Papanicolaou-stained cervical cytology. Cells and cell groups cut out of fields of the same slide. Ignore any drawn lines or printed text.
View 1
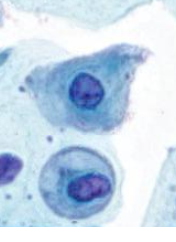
Finding: squamous metaplasia
Category: non-neoplastic finding
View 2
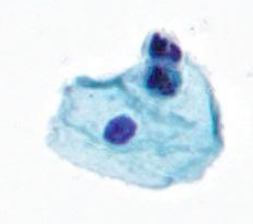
Finding: intermediate squamous cell(s)
Category: normal cellular component
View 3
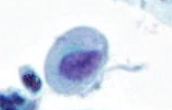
Finding: squamous metaplasia
Category: non-neoplastic finding
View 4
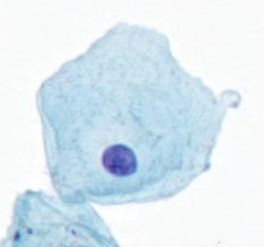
Finding: intermediate squamous cell(s)
Category: normal cellular component
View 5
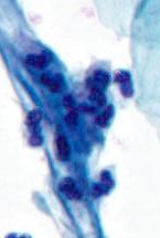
Finding: neutrophil(s)
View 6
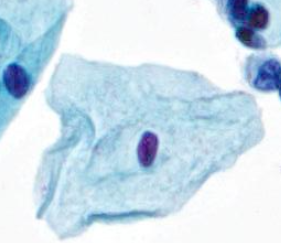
Finding: superficial squamous cell(s)
Category: normal cellular component
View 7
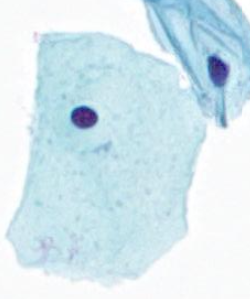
Finding: superficial squamous cell(s)
Category: normal cellular component
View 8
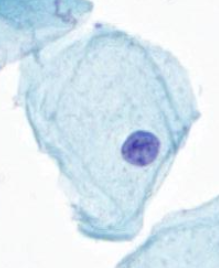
Finding: intermediate squamous cell(s)
Category: normal cellular component